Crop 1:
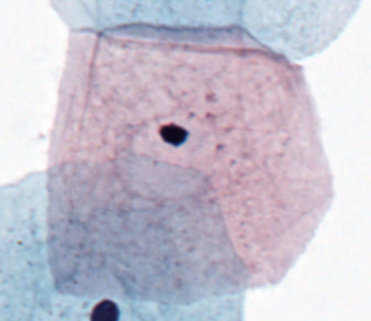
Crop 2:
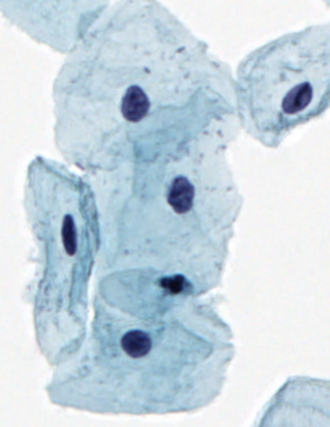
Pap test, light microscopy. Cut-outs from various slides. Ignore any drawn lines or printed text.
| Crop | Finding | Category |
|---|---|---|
| 1 | superficial squamous cell(s) | normal cellular component |
| 2 | intermediate squamous cell(s) | normal cellular component |